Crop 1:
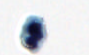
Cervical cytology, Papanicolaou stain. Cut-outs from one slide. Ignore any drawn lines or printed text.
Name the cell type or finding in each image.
Neutrophil(s).
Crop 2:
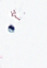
Read as neutrophil(s).
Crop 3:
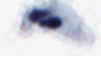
Interpretation: neutrophil(s).
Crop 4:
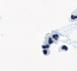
The finding here is neutrophil(s).
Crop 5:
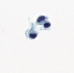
The finding here is neutrophil(s).
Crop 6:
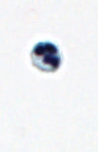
Interpretation: neutrophil(s).
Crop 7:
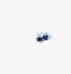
This shows neutrophil(s).
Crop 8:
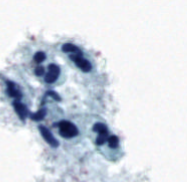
This shows neutrophil(s).